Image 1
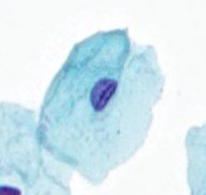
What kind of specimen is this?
Gynecologic cytology (Pap test).
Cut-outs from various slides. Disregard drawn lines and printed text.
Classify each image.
Interpretation: intermediate squamous cell(s).
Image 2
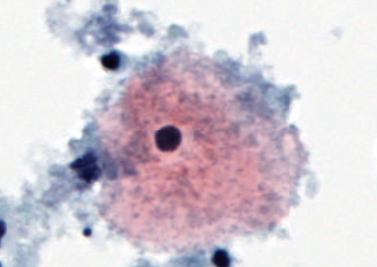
Shift in flora suggestive of bacterial vaginosis.
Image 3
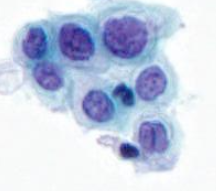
Atypical squamous cells, cannot exclude HSIL (ASC-H). Category: epithelial cell abnormality, squamous.
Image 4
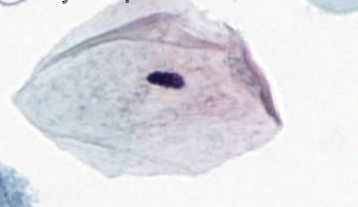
Seen here: superficial squamous cell(s) (category: normal cellular component).
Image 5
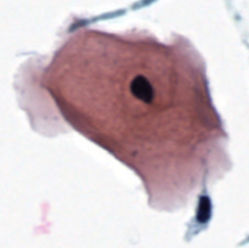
This shows superficial squamous cell(s).
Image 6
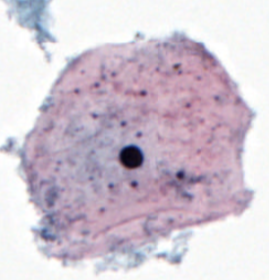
Superficial squamous cell(s).
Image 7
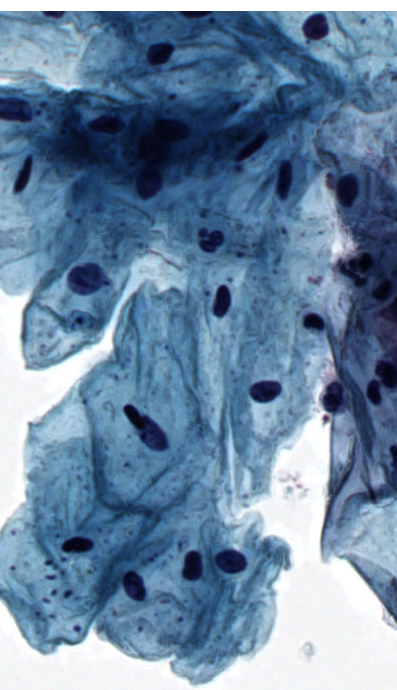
Intermediate squamous cell(s).
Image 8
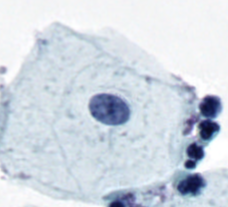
Intermediate squamous cell(s).